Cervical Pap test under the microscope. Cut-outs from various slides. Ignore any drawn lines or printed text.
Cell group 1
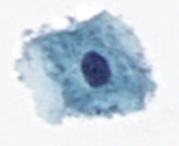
This shows intermediate squamous cell(s).
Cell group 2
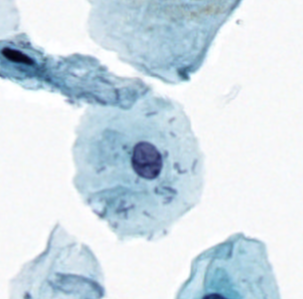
Seen here: intermediate squamous cell(s) (category: normal cellular component).
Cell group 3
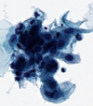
This shows squamous metaplasia.
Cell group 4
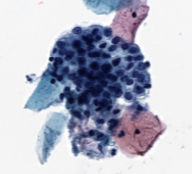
Endocervical cell(s). Category: normal cellular component.
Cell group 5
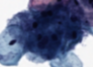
The finding here is shift in flora suggestive of bacterial vaginosis.
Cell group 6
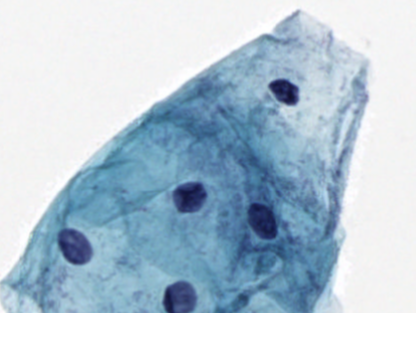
This shows intermediate squamous cell(s).
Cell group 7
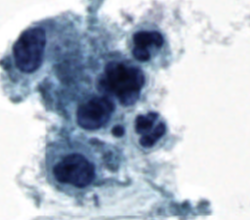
The finding here is squamous cell carcinoma (SCC).
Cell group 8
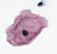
Seen here: superficial squamous cell(s) (category: normal cellular component).